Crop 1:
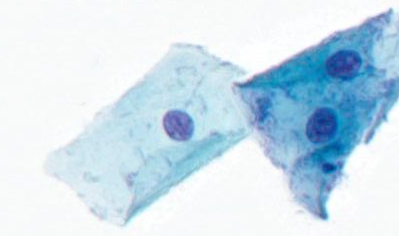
Cervical cytology, Papanicolaou stain.
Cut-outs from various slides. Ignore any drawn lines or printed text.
Seen here: intermediate squamous cell(s) (category: normal cellular component).
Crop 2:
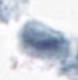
Trichomonas vaginalis.
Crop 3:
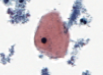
The finding here is superficial squamous cell(s).
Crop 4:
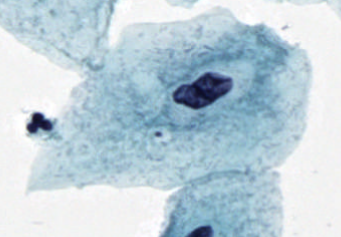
Interpretation: intermediate squamous cell(s).
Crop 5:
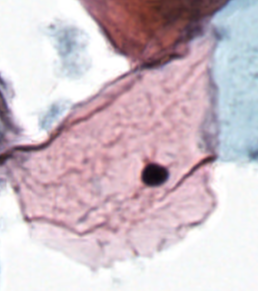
Read as superficial squamous cell(s).